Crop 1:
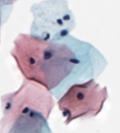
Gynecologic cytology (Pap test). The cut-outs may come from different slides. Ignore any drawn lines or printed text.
Seen here: superficial squamous cell(s) (category: normal cellular component).
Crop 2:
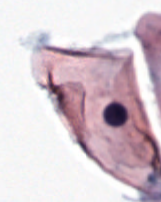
The finding here is superficial squamous cell(s).
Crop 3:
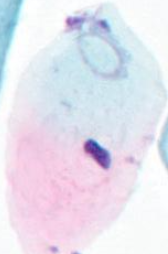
This shows superficial squamous cell(s).
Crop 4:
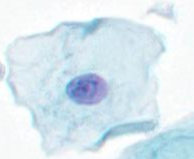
Intermediate squamous cell(s). Category: normal cellular component.
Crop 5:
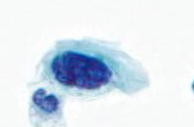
The finding here is ASC-H.